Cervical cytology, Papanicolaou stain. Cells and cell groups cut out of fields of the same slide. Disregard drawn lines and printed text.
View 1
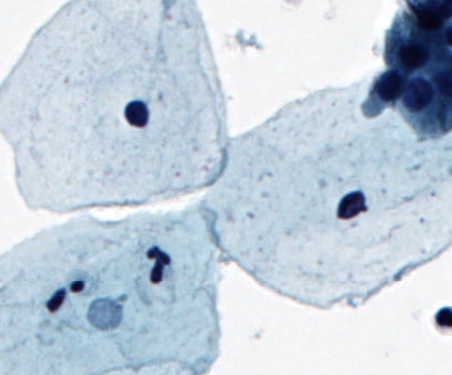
Superficial squamous cell(s).
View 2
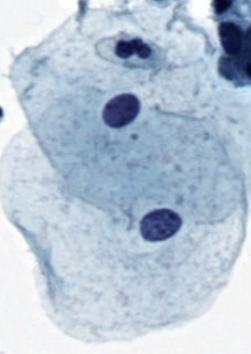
This shows intermediate squamous cell(s).
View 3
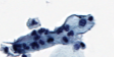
This shows neutrophil(s).
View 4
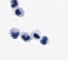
This shows neutrophil(s).
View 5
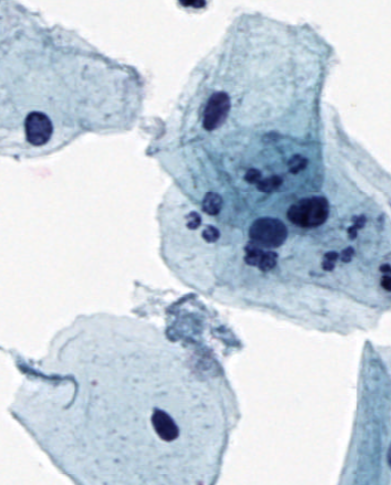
The finding here is intermediate squamous cell(s).
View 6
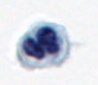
Read as neutrophil(s).
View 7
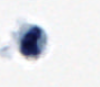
This shows neutrophil(s).
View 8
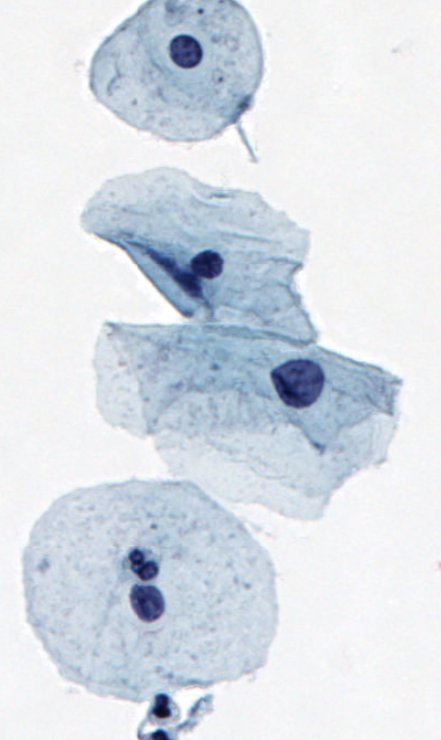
The finding here is intermediate squamous cell(s).